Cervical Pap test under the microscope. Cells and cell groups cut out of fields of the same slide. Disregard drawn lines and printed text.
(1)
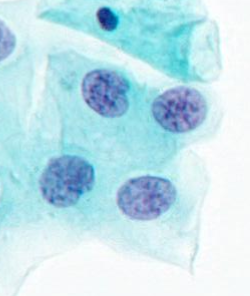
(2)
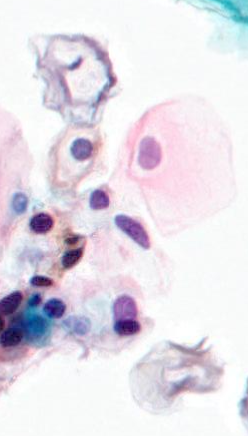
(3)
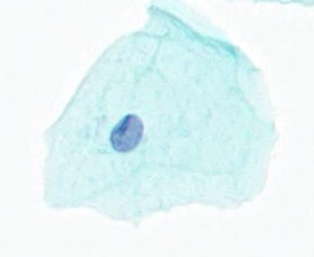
Image 1: LSIL
Image 2: atypical squamous cells of undetermined significance (ASC-US)
Image 3: intermediate squamous cell(s)